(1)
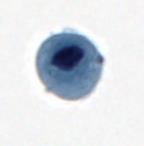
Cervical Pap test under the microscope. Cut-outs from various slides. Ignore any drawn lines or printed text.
Finding: squamous metaplasia
Category: non-neoplastic finding
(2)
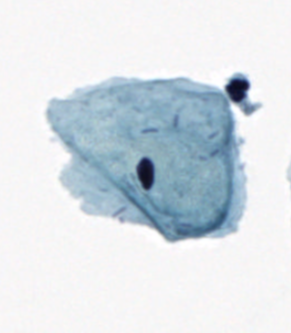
Finding: superficial squamous cell(s)
Category: normal cellular component
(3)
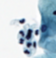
Finding: neutrophil(s)
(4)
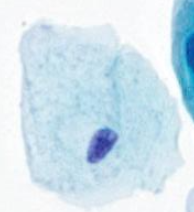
Finding: intermediate squamous cell(s)
Category: normal cellular component
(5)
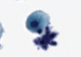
Finding: squamous metaplasia
Category: non-neoplastic finding
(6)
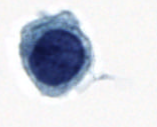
Finding: low-grade squamous intraepithelial lesion (LSIL)
Category: epithelial cell abnormality, squamous